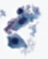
Pap test, light microscopy.
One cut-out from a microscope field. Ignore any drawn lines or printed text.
Finding: squamous metaplasia
Category: non-neoplastic finding